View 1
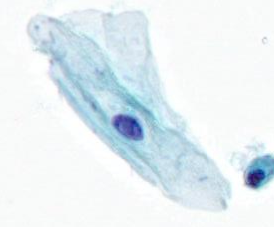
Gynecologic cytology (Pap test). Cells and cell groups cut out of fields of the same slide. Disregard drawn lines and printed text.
Seen here: intermediate squamous cell(s) (category: normal cellular component).
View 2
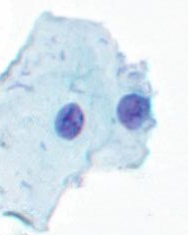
Intermediate squamous cell(s). Category: normal cellular component.
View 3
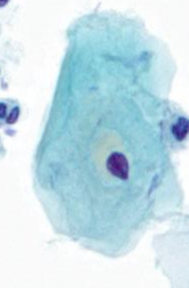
This shows superficial squamous cell(s).
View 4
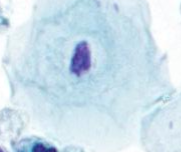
The finding here is intermediate squamous cell(s).
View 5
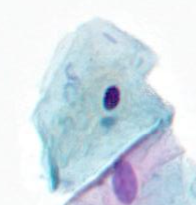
Interpretation: superficial squamous cell(s).
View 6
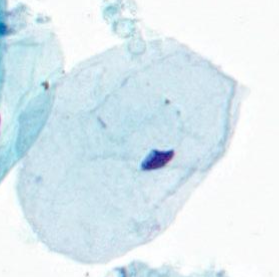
The finding here is superficial squamous cell(s).